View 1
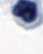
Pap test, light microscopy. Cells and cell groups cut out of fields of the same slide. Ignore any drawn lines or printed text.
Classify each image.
Polymorphonuclear neutrophil(s).
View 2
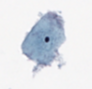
This shows superficial squamous cell(s).
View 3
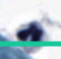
The finding here is polymorphonuclear neutrophil(s).
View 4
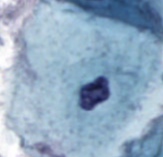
Superficial squamous cell(s). Category: normal cellular component.
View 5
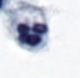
Polymorphonuclear neutrophil(s).
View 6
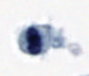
Read as polymorphonuclear neutrophil(s).